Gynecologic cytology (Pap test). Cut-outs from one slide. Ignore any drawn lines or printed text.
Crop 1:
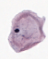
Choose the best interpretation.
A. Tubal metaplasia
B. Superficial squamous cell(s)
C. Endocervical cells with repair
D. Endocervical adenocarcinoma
B. Superficial squamous cell(s)
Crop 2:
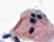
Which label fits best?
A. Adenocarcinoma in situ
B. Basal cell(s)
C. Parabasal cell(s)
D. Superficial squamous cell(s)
D. Superficial squamous cell(s)
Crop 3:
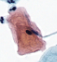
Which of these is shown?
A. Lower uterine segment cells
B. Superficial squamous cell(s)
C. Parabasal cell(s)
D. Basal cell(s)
B. Superficial squamous cell(s)